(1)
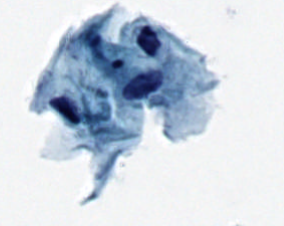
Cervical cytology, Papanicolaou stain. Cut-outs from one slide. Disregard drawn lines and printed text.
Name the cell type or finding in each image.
Seen here: squamous metaplasia (category: non-neoplastic finding).
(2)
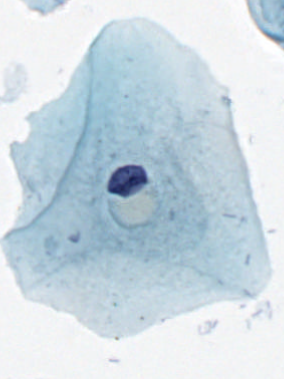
Superficial squamous cell(s).
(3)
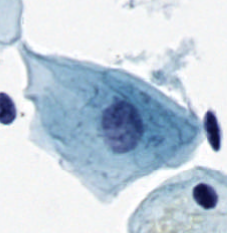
Intermediate squamous cell(s).
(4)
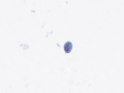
This shows lymphocyte(s).
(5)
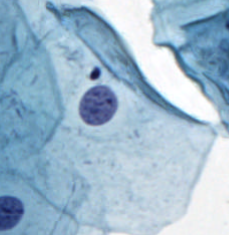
Seen here: intermediate squamous cell(s) (category: normal cellular component).